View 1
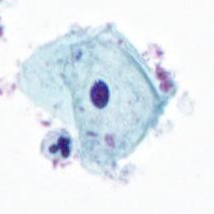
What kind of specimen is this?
Papanicolaou-stained cervical cytology.
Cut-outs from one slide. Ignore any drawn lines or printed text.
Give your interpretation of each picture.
Superficial squamous cell(s). Category: normal cellular component.
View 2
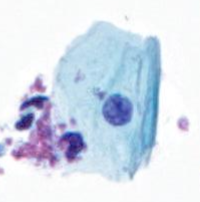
Intermediate squamous cell(s).
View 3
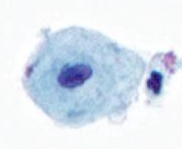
Parabasal cell(s). Category: normal cellular component.
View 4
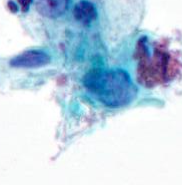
High-grade squamous intraepithelial lesion (HSIL). Category: epithelial cell abnormality, squamous.
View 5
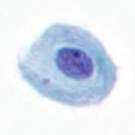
This shows parabasal cell(s).